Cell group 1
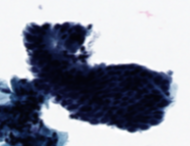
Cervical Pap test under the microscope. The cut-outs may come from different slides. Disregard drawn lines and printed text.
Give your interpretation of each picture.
Seen here: endocervical glandular cell(s) (category: normal cellular component).
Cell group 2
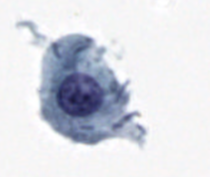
Read as squamous metaplasia.
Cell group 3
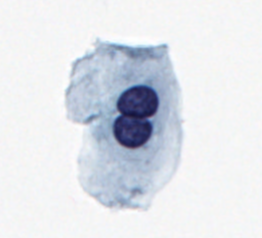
The finding here is ASC-US.
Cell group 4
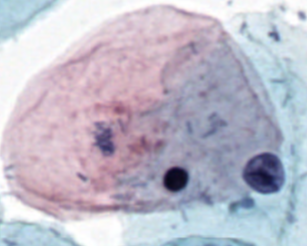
Superficial squamous cell(s).
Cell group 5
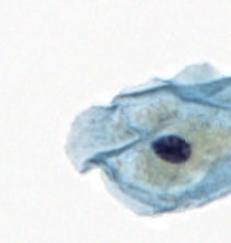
This shows intermediate squamous cell(s).